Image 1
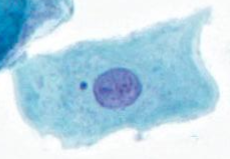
Papanicolaou-stained cervical cytology.
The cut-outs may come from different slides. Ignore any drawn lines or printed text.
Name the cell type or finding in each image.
This shows intermediate squamous cell(s).
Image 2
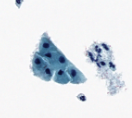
Seen here: squamous metaplasia (category: non-neoplastic finding).
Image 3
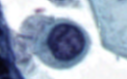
The finding here is ASC-H.
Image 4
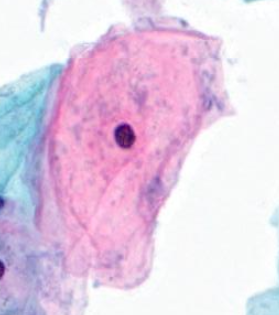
This shows superficial squamous cell(s).
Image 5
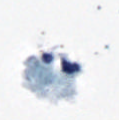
The finding here is polymorphonuclear neutrophil(s).
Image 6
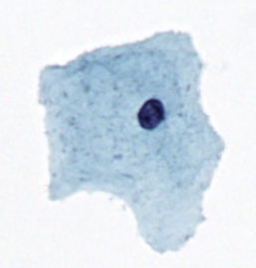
Intermediate squamous cell(s).
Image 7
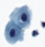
Squamous metaplasia.
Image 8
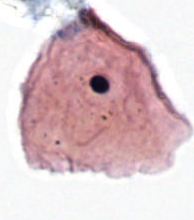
This shows superficial squamous cell(s).